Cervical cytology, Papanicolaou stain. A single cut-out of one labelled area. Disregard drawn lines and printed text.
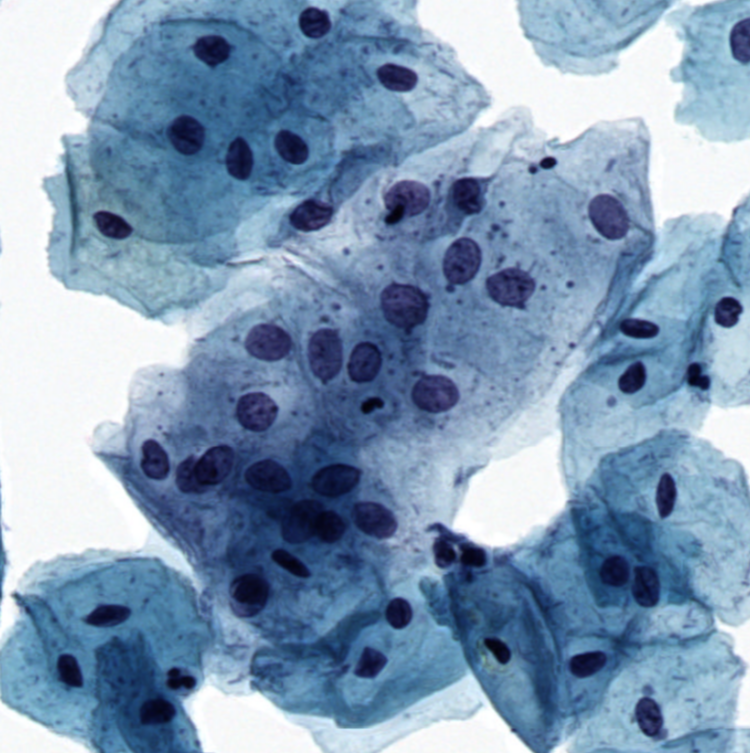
Interpretation: intermediate squamous cell(s).